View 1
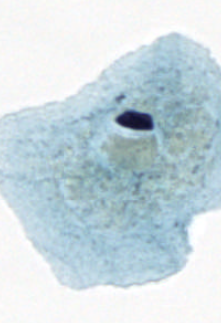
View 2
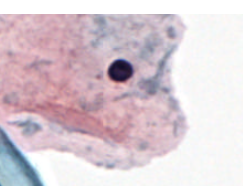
Pap test, light microscopy.
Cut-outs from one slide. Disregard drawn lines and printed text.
View 1: superficial squamous cell(s)
View 2: superficial squamous cell(s)